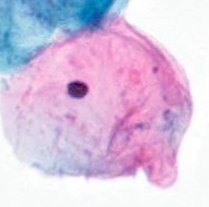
Cervical cytology, Papanicolaou stain.
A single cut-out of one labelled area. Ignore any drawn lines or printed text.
This shows superficial squamous cell(s).